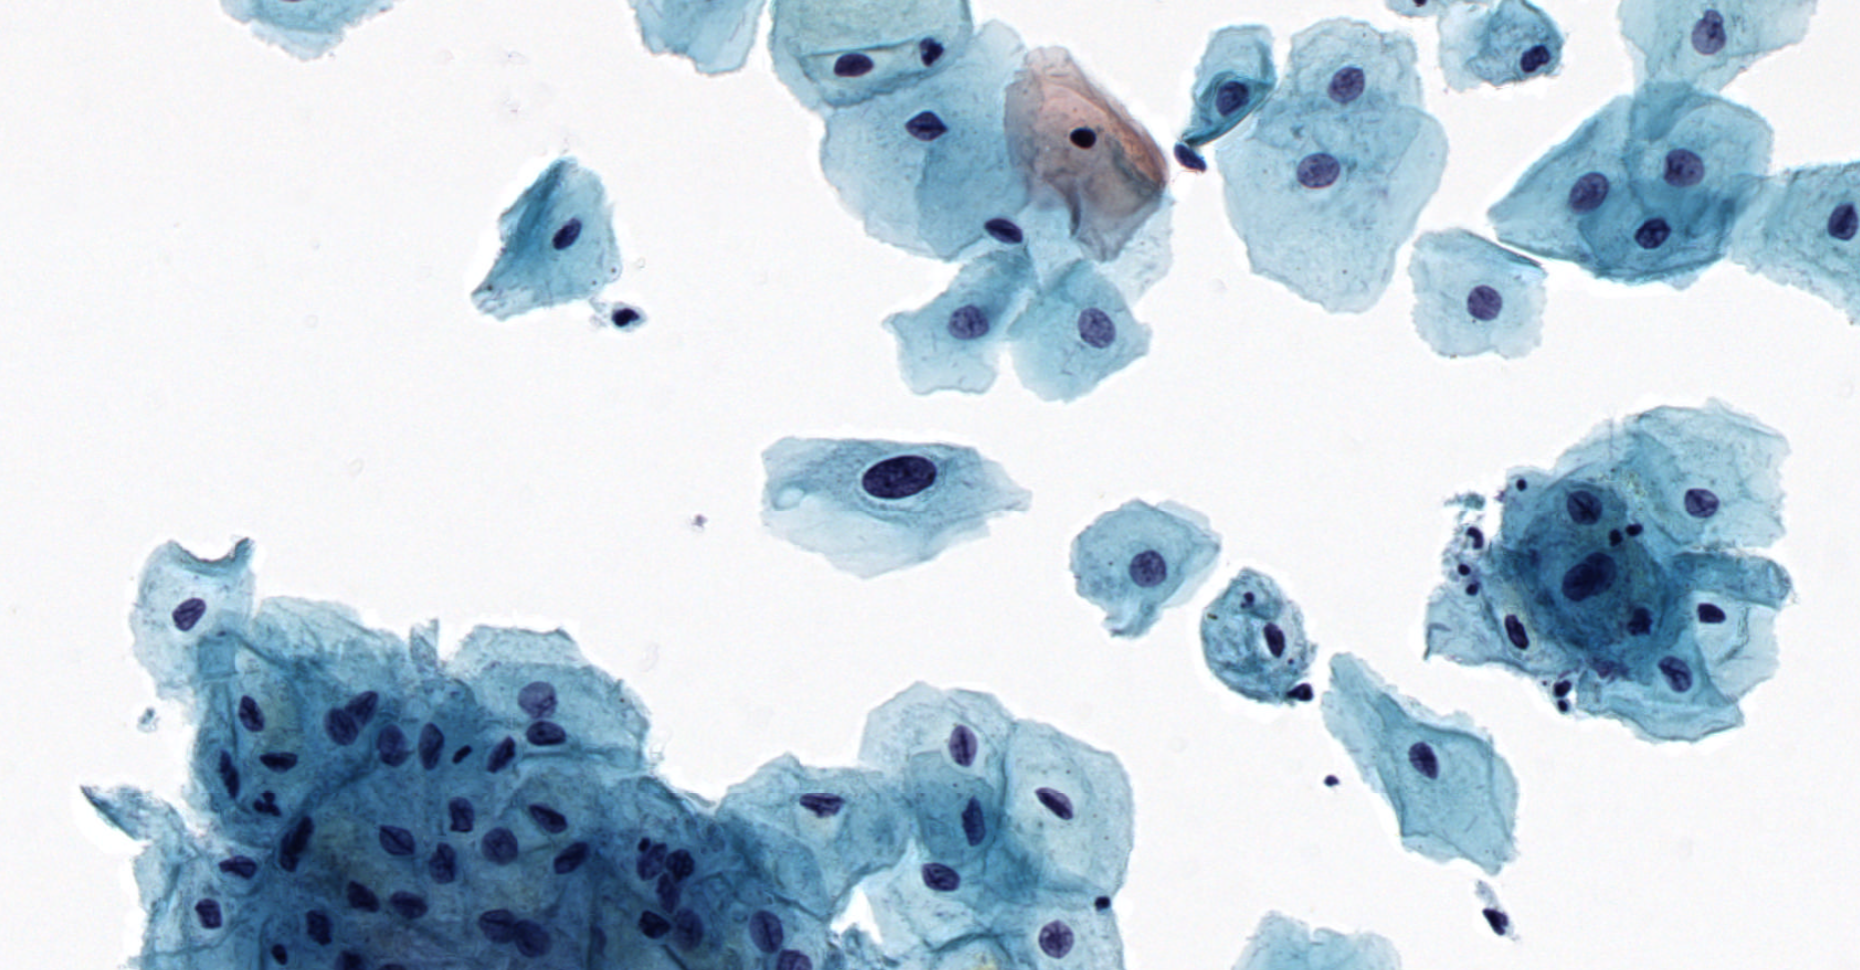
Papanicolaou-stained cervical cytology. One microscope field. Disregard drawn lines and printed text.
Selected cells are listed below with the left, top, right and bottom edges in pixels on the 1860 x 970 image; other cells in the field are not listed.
1. Intermediate squamous cell(s): left=124, top=528, right=286, bottom=685
2. Intermediate squamous cell(s): left=406, top=628, right=651, bottom=788
3. Intermediate squamous cell(s): left=411, top=115, right=723, bottom=351
4. Atypical squamous cells of undetermined significance (ASC-US): left=702, top=400, right=1069, bottom=611
5. Intermediate squamous cell(s): left=837, top=683, right=1226, bottom=970
6. Intermediate squamous cell(s): left=1189, top=25, right=1464, bottom=318
7. Intermediate squamous cell(s): left=1405, top=200, right=1565, bottom=379